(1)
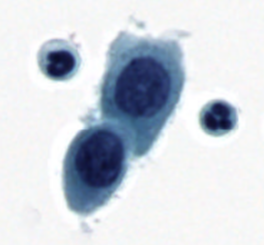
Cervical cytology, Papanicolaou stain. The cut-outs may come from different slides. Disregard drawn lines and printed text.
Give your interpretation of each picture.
Interpretation: atypical squamous cells, cannot exclude HSIL (ASC-H).
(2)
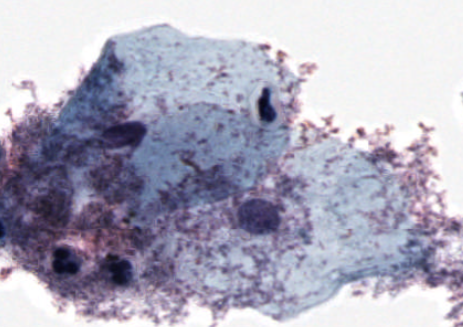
This shows intermediate squamous cell(s).
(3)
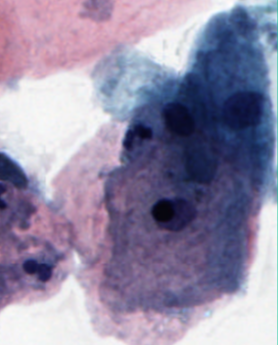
Seen here: Gardnerella vaginalis (shift in flora suggestive of bacterial vaginosis) (category: organism).
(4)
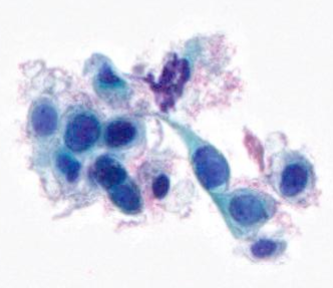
HSIL.
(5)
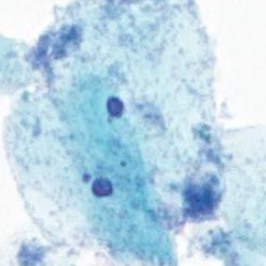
Gardnerella vaginalis (shift in flora suggestive of bacterial vaginosis).
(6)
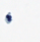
The finding here is neutrophil(s).
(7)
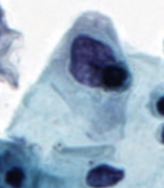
Interpretation: low-grade squamous intraepithelial lesion (LSIL).
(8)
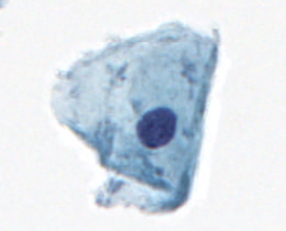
Intermediate squamous cell(s). Category: normal cellular component.